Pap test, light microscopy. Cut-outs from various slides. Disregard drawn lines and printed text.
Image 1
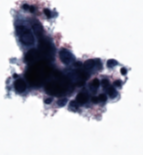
{"finding": "HSV-infected cell(s)", "category": "organism"}
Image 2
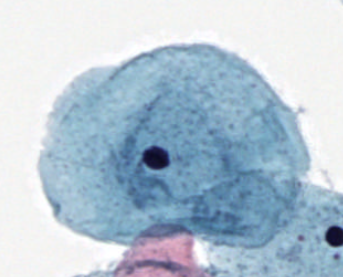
{"finding": "superficial squamous cell(s)", "category": "normal cellular component"}
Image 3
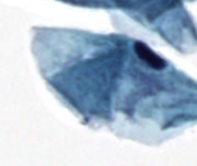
{"finding": "superficial squamous cell(s)", "category": "normal cellular component"}
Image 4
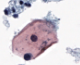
{"finding": "superficial squamous cell(s)", "category": "normal cellular component"}
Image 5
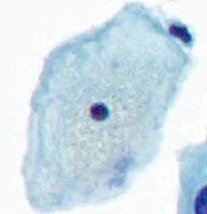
{"finding": "superficial squamous cell(s)", "category": "normal cellular component"}